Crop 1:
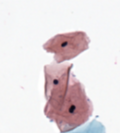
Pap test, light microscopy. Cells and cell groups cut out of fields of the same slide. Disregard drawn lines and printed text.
The finding here is superficial squamous cell(s).
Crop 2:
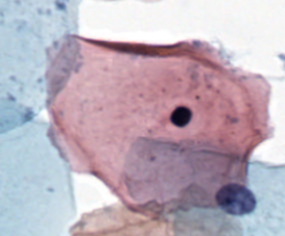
Interpretation: superficial squamous cell(s).
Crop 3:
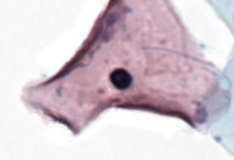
Interpretation: superficial squamous cell(s).
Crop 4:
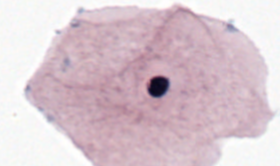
Interpretation: superficial squamous cell(s).
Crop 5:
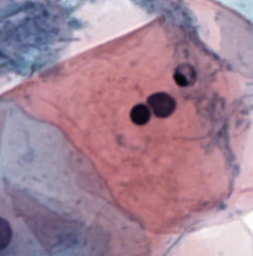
Seen here: superficial squamous cell(s) (category: normal cellular component).
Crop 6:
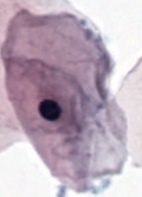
The finding here is superficial squamous cell(s).
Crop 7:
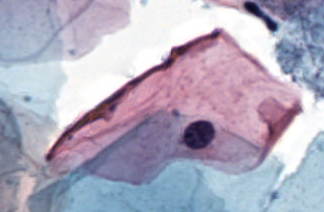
Interpretation: superficial squamous cell(s).
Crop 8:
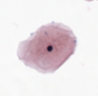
Superficial squamous cell(s).